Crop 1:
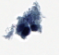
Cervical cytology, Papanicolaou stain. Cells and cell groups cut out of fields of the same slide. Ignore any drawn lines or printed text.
Interpretation: high-grade squamous intraepithelial lesion (HSIL).
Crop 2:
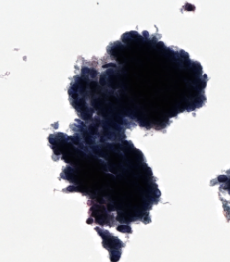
High-grade squamous intraepithelial lesion (HSIL).
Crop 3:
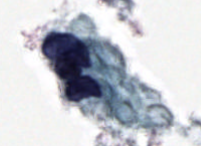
The finding here is high-grade squamous intraepithelial lesion (HSIL).
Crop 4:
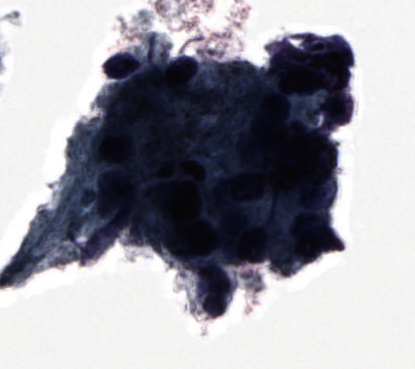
The finding here is high-grade squamous intraepithelial lesion (HSIL).
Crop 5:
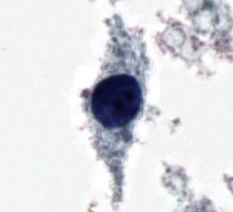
This shows LSIL.
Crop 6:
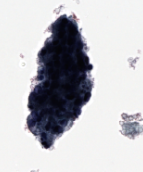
The finding here is high-grade squamous intraepithelial lesion (HSIL).
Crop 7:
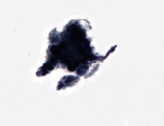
This shows high-grade squamous intraepithelial lesion (HSIL).